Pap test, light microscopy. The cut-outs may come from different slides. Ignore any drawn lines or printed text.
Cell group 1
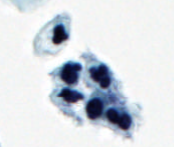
Interpretation: polymorphonuclear neutrophil(s).
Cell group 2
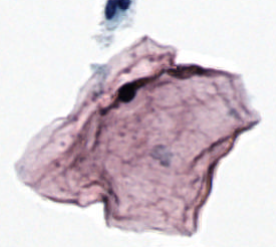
Superficial squamous cell(s). Category: normal cellular component.
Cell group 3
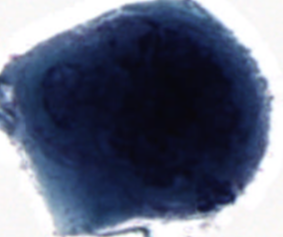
Read as HSV-infected cell(s).
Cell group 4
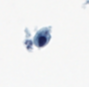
This shows ASC-H.
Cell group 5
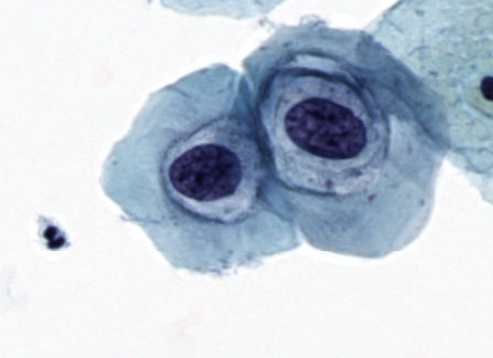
Seen here: low-grade squamous intraepithelial lesion (LSIL) (category: epithelial cell abnormality, squamous).